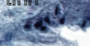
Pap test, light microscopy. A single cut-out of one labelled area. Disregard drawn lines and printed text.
Interpretation: polymorphonuclear neutrophil(s).